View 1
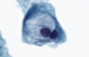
Papanicolaou-stained cervical cytology.
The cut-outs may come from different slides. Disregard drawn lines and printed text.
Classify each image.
Read as low-grade squamous intraepithelial lesion (LSIL).
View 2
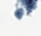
Seen here: Trichomonas vaginalis (category: organism).
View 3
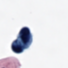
Atypical squamous cells, cannot exclude HSIL (ASC-H). Category: epithelial cell abnormality, squamous.
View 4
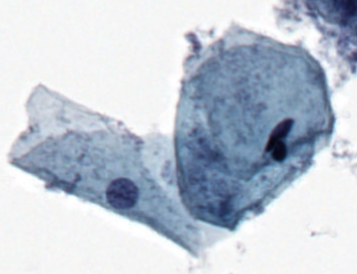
Intermediate squamous cell(s).
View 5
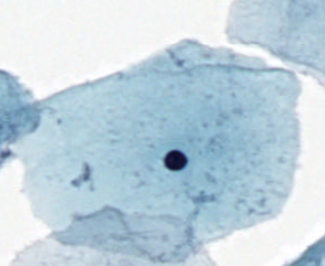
This shows superficial squamous cell(s).
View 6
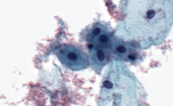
Squamous metaplasia.